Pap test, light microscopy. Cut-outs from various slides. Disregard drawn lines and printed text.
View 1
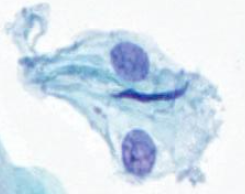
{"finding": "intermediate squamous cell(s)", "category": "normal cellular component"}
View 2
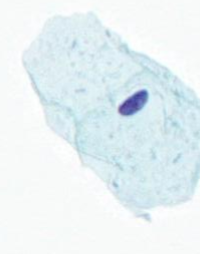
{"finding": "superficial squamous cell(s)", "category": "normal cellular component"}
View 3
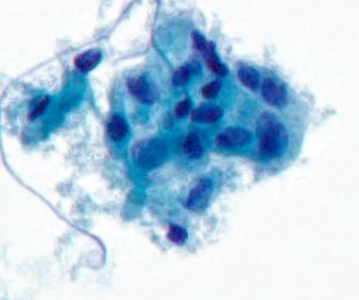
{"finding": "parabasal cell(s)", "category": "normal cellular component"}
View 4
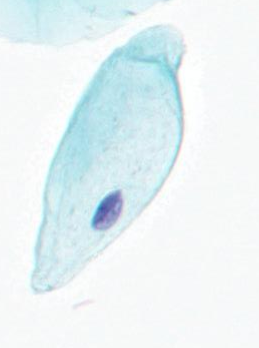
{"finding": "intermediate squamous cell(s)", "category": "normal cellular component"}
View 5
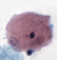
{"finding": "superficial squamous cell(s)", "category": "normal cellular component"}